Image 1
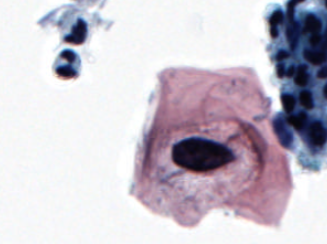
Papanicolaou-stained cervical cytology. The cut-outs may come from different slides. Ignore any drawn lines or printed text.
Low-grade squamous intraepithelial lesion (LSIL). Category: epithelial cell abnormality, squamous.
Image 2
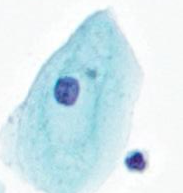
Read as intermediate squamous cell(s).
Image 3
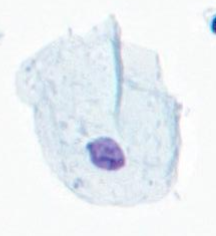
Intermediate squamous cell(s). Category: normal cellular component.
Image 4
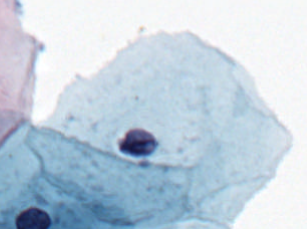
Seen here: superficial squamous cell(s) (category: normal cellular component).
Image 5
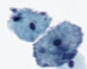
Read as Gardnerella vaginalis.
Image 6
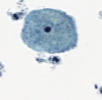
This shows superficial squamous cell(s).